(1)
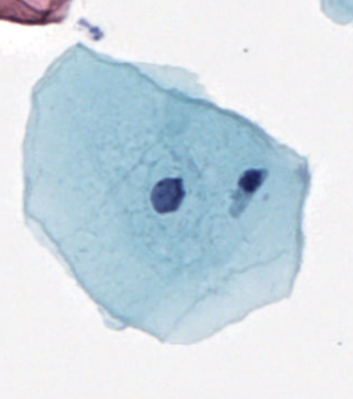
Cervical Pap test under the microscope.
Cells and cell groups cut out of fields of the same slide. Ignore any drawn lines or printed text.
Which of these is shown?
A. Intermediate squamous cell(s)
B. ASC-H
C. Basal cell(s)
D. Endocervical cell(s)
A. Intermediate squamous cell(s)
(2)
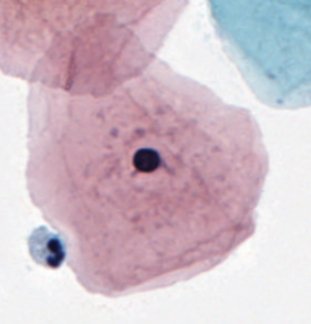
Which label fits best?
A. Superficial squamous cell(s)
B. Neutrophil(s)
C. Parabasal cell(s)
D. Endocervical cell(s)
A. Superficial squamous cell(s)
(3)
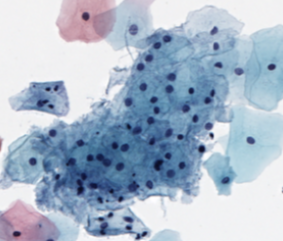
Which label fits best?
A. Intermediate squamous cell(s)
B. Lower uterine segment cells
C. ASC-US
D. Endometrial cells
A. Intermediate squamous cell(s)